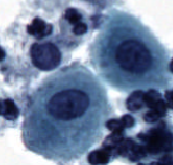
Papanicolaou-stained cervical cytology.
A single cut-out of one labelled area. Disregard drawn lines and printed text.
{"finding": "parabasal cell(s)", "category": "normal cellular component"}